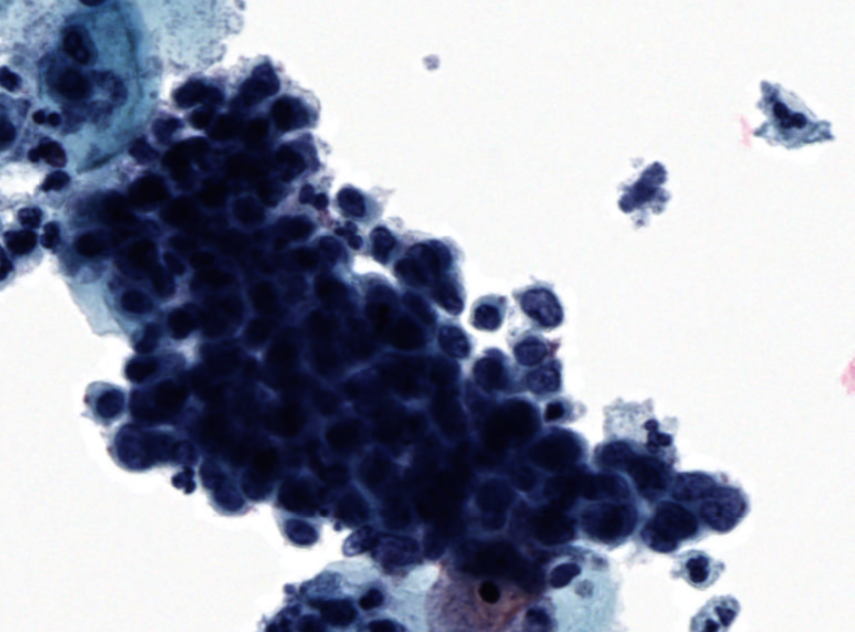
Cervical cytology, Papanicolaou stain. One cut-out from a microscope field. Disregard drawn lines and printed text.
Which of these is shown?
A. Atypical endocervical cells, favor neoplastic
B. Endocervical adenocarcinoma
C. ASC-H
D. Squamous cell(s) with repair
C. ASC-H